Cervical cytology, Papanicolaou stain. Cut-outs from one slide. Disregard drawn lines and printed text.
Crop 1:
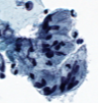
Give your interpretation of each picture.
Seen here: endocervical cell(s) (category: normal cellular component).
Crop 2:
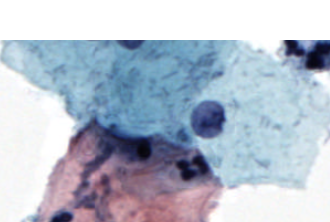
Read as intermediate squamous cell(s).
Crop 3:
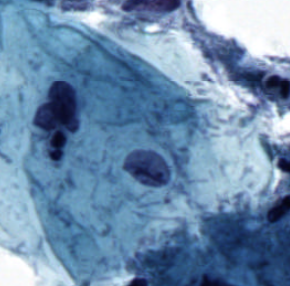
Seen here: intermediate squamous cell(s) (category: normal cellular component).
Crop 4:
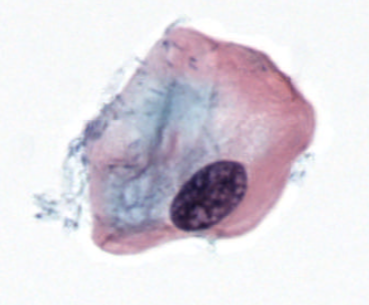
Interpretation: low-grade squamous intraepithelial lesion (LSIL).
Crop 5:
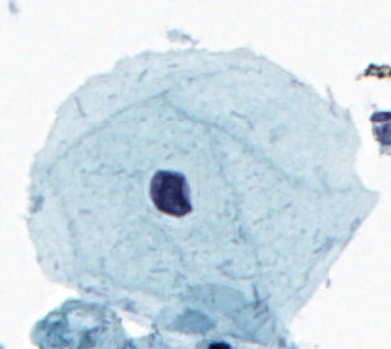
This shows intermediate squamous cell(s).